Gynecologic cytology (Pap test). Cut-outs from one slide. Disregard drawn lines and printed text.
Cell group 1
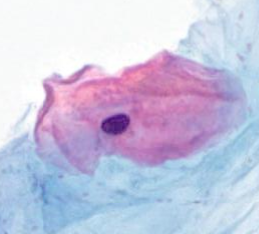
The finding here is superficial squamous cell(s).
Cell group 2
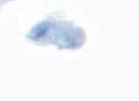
Read as Trichomonas vaginalis.
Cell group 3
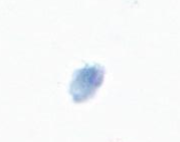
Trichomonas vaginalis.
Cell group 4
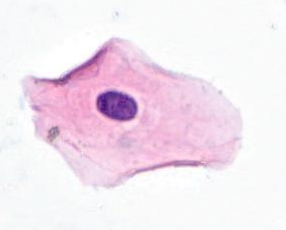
This shows squamous cell(s) with a perinuclear halo.
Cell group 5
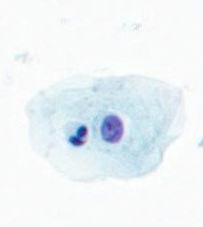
Intermediate squamous cell(s).